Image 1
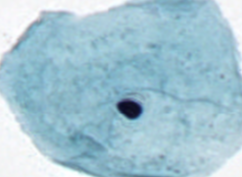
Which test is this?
Pap test, light microscopy.
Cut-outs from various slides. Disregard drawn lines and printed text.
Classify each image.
Superficial squamous cell(s). Category: normal cellular component.
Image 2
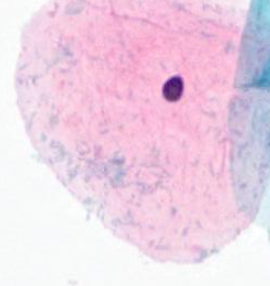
Seen here: superficial squamous cell(s) (category: normal cellular component).
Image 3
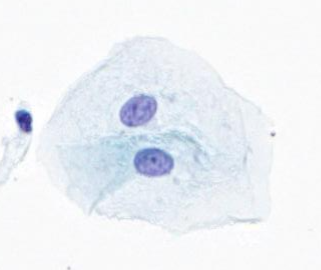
The finding here is intermediate squamous cell(s).
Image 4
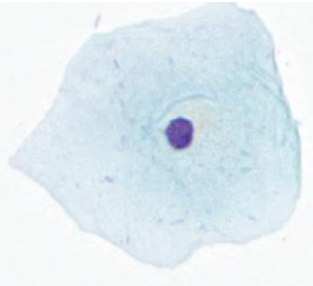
Seen here: superficial squamous cell(s) (category: normal cellular component).
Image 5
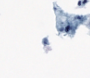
Trichomonas vaginalis.